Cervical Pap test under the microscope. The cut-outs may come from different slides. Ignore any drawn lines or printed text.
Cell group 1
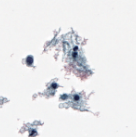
The finding here is Candida spp.
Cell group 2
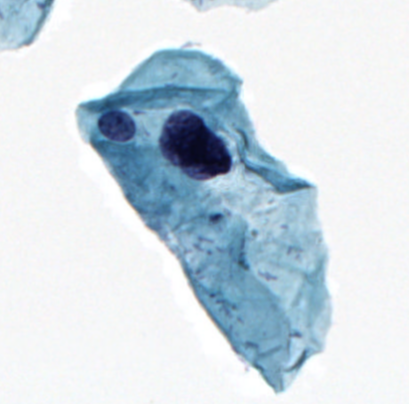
Low-grade squamous intraepithelial lesion (LSIL). Category: epithelial cell abnormality, squamous.
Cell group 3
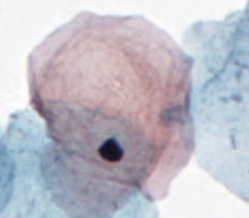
Interpretation: superficial squamous cell(s).